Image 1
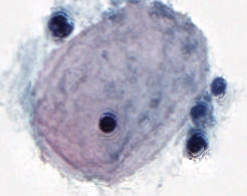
Gynecologic cytology (Pap test).
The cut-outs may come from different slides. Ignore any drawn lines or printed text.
Finding: superficial squamous cell(s)
Category: normal cellular component
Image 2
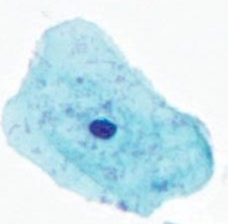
Finding: intermediate squamous cell(s)
Category: normal cellular component
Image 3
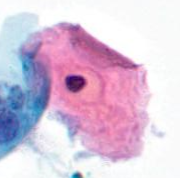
Finding: superficial squamous cell(s)
Category: normal cellular component
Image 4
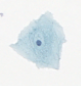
Finding: superficial squamous cell(s)
Category: normal cellular component